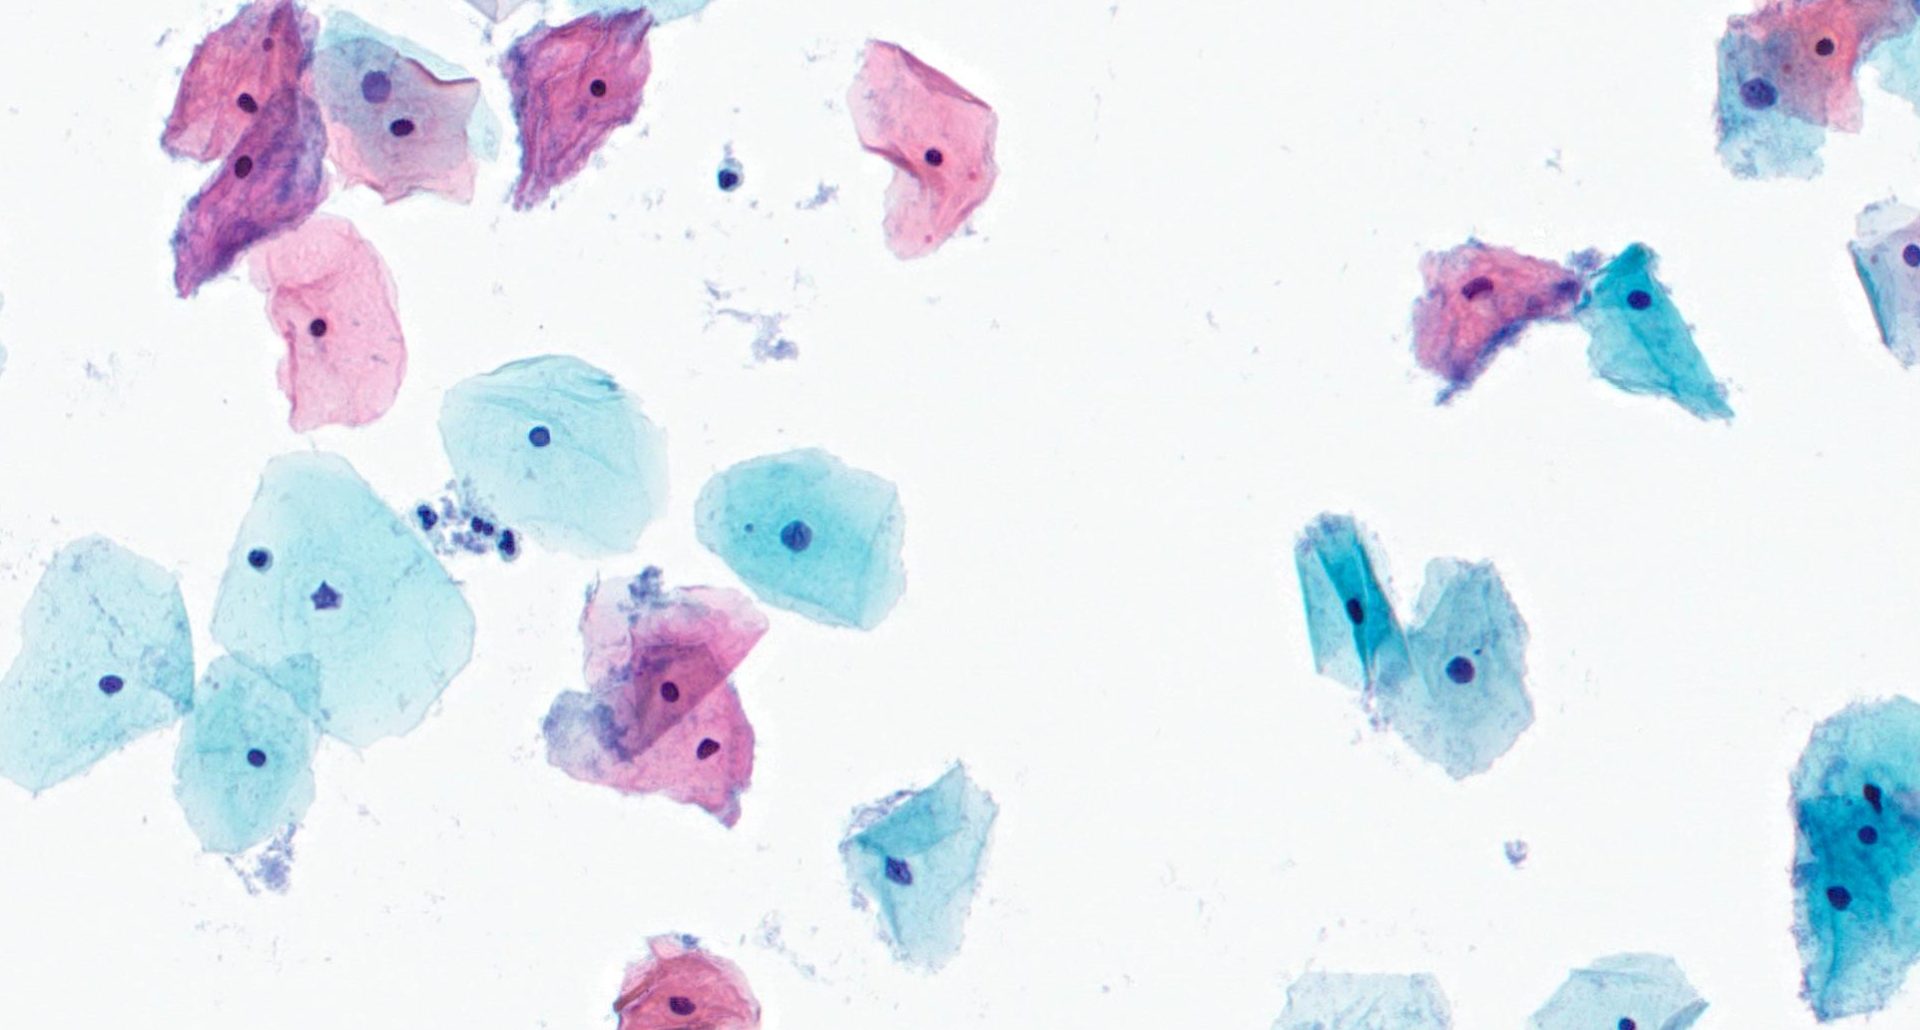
Cervical Pap test under the microscope.
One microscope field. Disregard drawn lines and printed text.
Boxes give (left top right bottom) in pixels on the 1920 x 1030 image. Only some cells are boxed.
Superficial squamous cell(s) at (11 453 512 929)
Superficial squamous cell(s) at (435 327 679 570)
Intermediate squamous cell(s) at (674 415 941 661)
Intermediate squamous cell(s) at (799 739 1029 981)
Superficial squamous cell(s) at (817 29 1020 268)
Intermediate squamous cell(s) at (1247 496 1575 794)